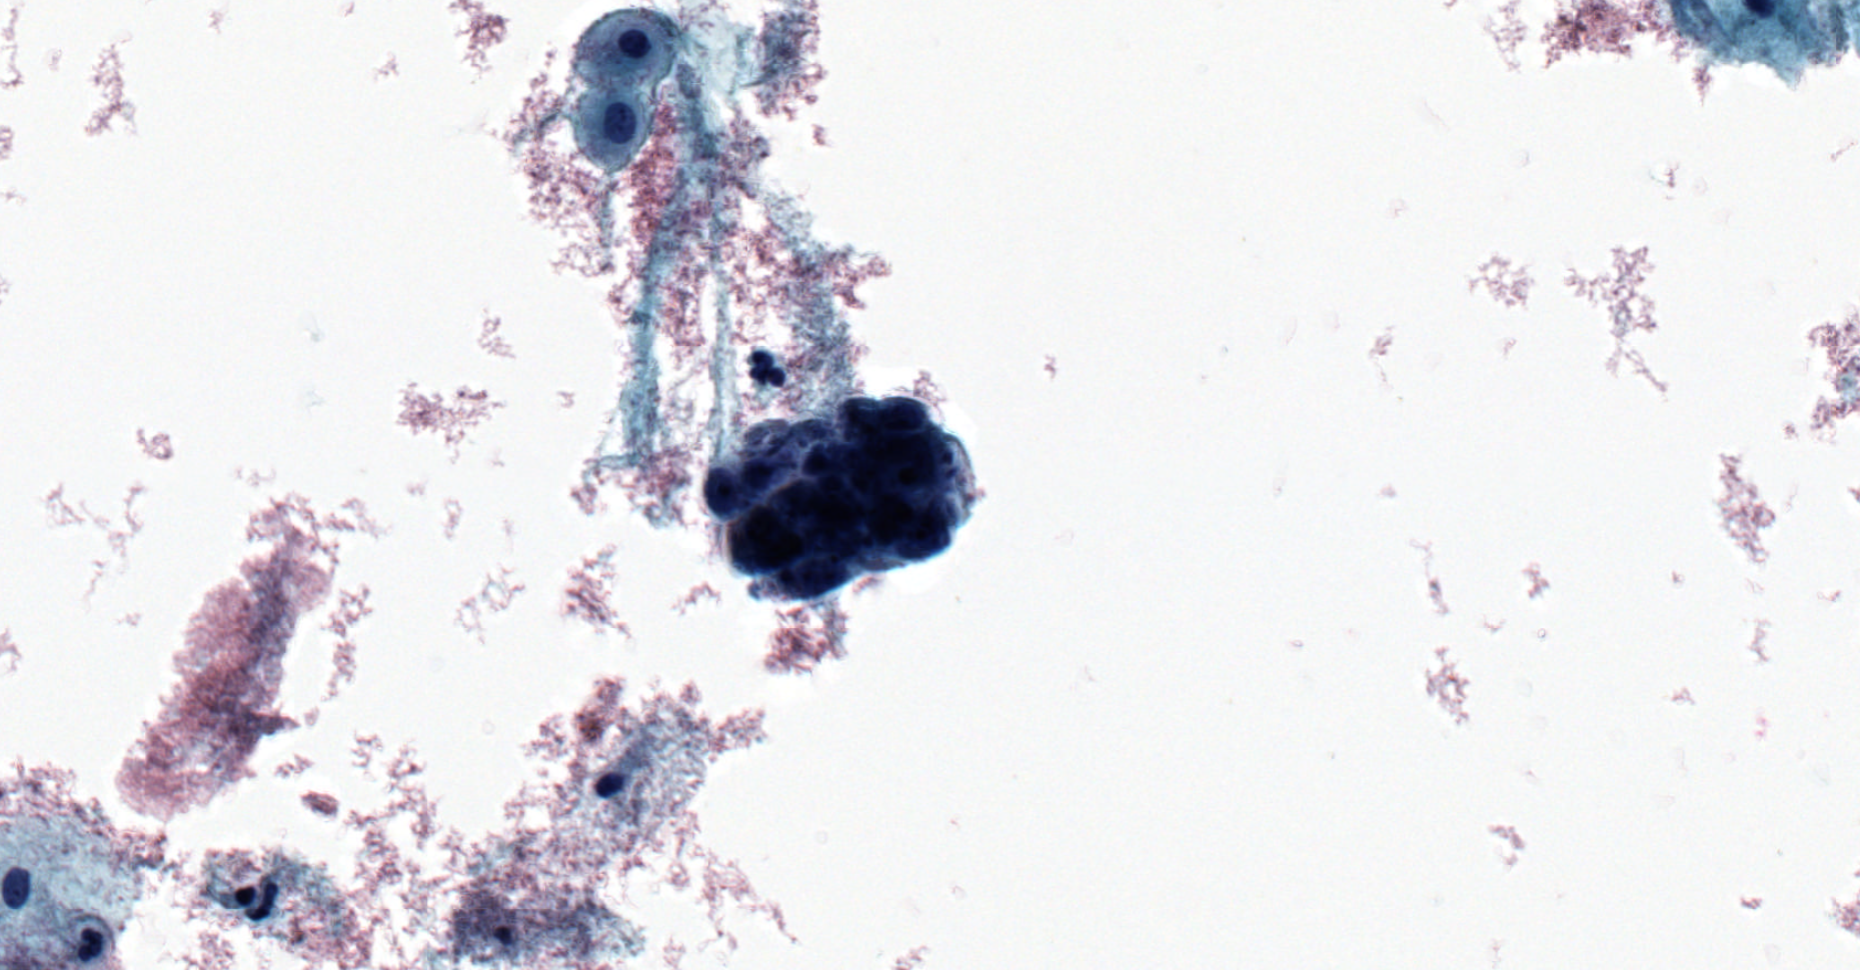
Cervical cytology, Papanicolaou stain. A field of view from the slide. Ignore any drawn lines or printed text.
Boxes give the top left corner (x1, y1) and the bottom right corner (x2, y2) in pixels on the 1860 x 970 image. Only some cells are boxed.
Intermediate squamous cell(s) at x1=6, y1=779, x2=155, y2=970